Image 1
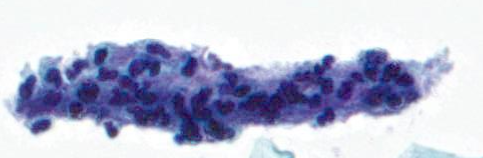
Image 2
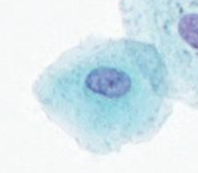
Cervical Pap test under the microscope.
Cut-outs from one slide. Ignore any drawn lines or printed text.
Image 1: neutrophil(s)
Image 2: squamous metaplasia